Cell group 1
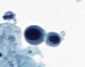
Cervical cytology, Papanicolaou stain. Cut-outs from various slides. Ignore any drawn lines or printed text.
Finding: atypical squamous cells, cannot exclude HSIL (ASC-H)
Category: epithelial cell abnormality, squamous
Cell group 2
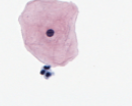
Finding: superficial squamous cell(s)
Category: normal cellular component
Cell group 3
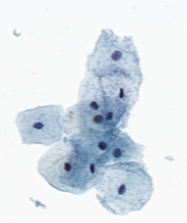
Finding: intermediate squamous cell(s)
Category: normal cellular component